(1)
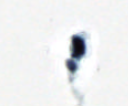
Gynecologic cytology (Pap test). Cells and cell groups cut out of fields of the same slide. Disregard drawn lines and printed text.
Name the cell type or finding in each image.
Read as neutrophil(s).
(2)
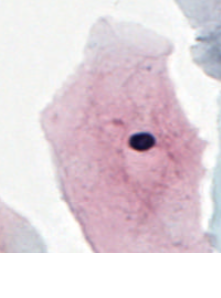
This shows superficial squamous cell(s).